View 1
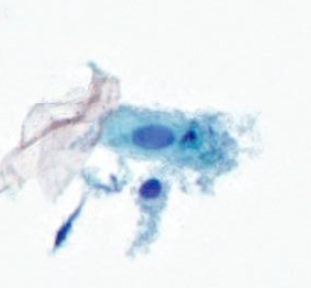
Pap test, light microscopy.
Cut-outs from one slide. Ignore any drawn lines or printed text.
{"finding": "parabasal cell(s)", "category": "normal cellular component"}
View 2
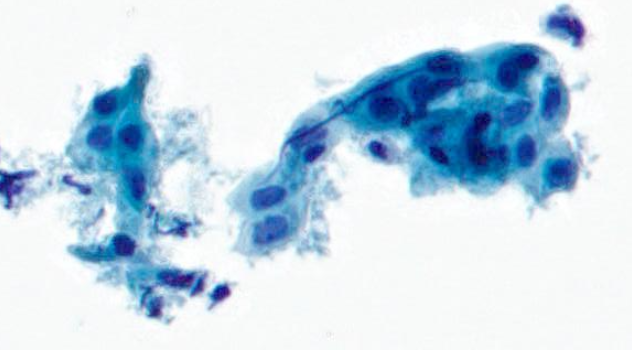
{"finding": "parabasal cell(s)", "category": "normal cellular component"}
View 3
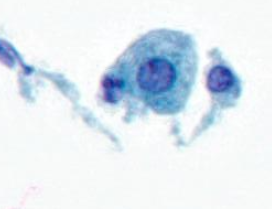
{"finding": "parabasal cell(s)", "category": "normal cellular component"}